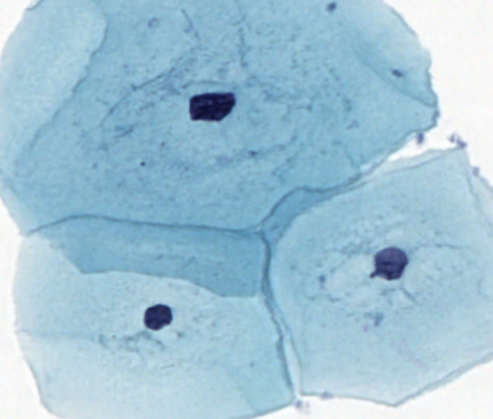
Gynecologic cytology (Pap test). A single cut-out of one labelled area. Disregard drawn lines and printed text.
Read as intermediate squamous cell(s).